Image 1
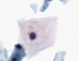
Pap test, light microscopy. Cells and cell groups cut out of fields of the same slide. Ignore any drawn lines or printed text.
Superficial squamous cell(s).
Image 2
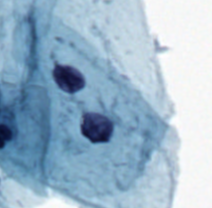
Interpretation: intermediate squamous cell(s).
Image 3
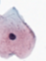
The finding here is superficial squamous cell(s).
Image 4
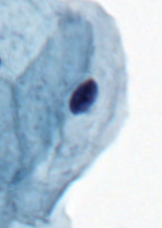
Seen here: superficial squamous cell(s) (category: normal cellular component).